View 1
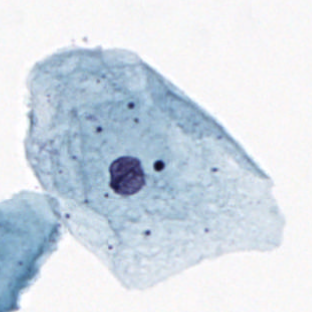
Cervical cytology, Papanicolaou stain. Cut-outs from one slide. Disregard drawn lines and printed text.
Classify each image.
Read as intermediate squamous cell(s).
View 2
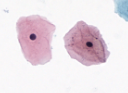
The finding here is superficial squamous cell(s).
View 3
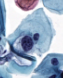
This shows low-grade squamous intraepithelial lesion (LSIL).
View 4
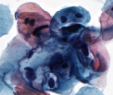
Read as low-grade squamous intraepithelial lesion (LSIL).
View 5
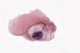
This shows low-grade squamous intraepithelial lesion (LSIL).
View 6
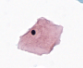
Read as superficial squamous cell(s).
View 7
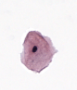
Seen here: superficial squamous cell(s) (category: normal cellular component).
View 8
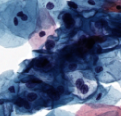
Low-grade squamous intraepithelial lesion (LSIL).